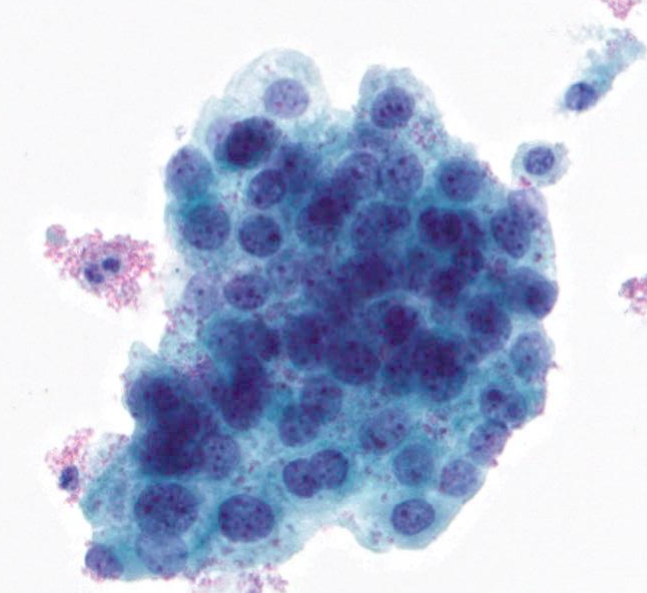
Pap test, light microscopy.
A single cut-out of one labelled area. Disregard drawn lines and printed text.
Interpretation: squamous metaplasia.